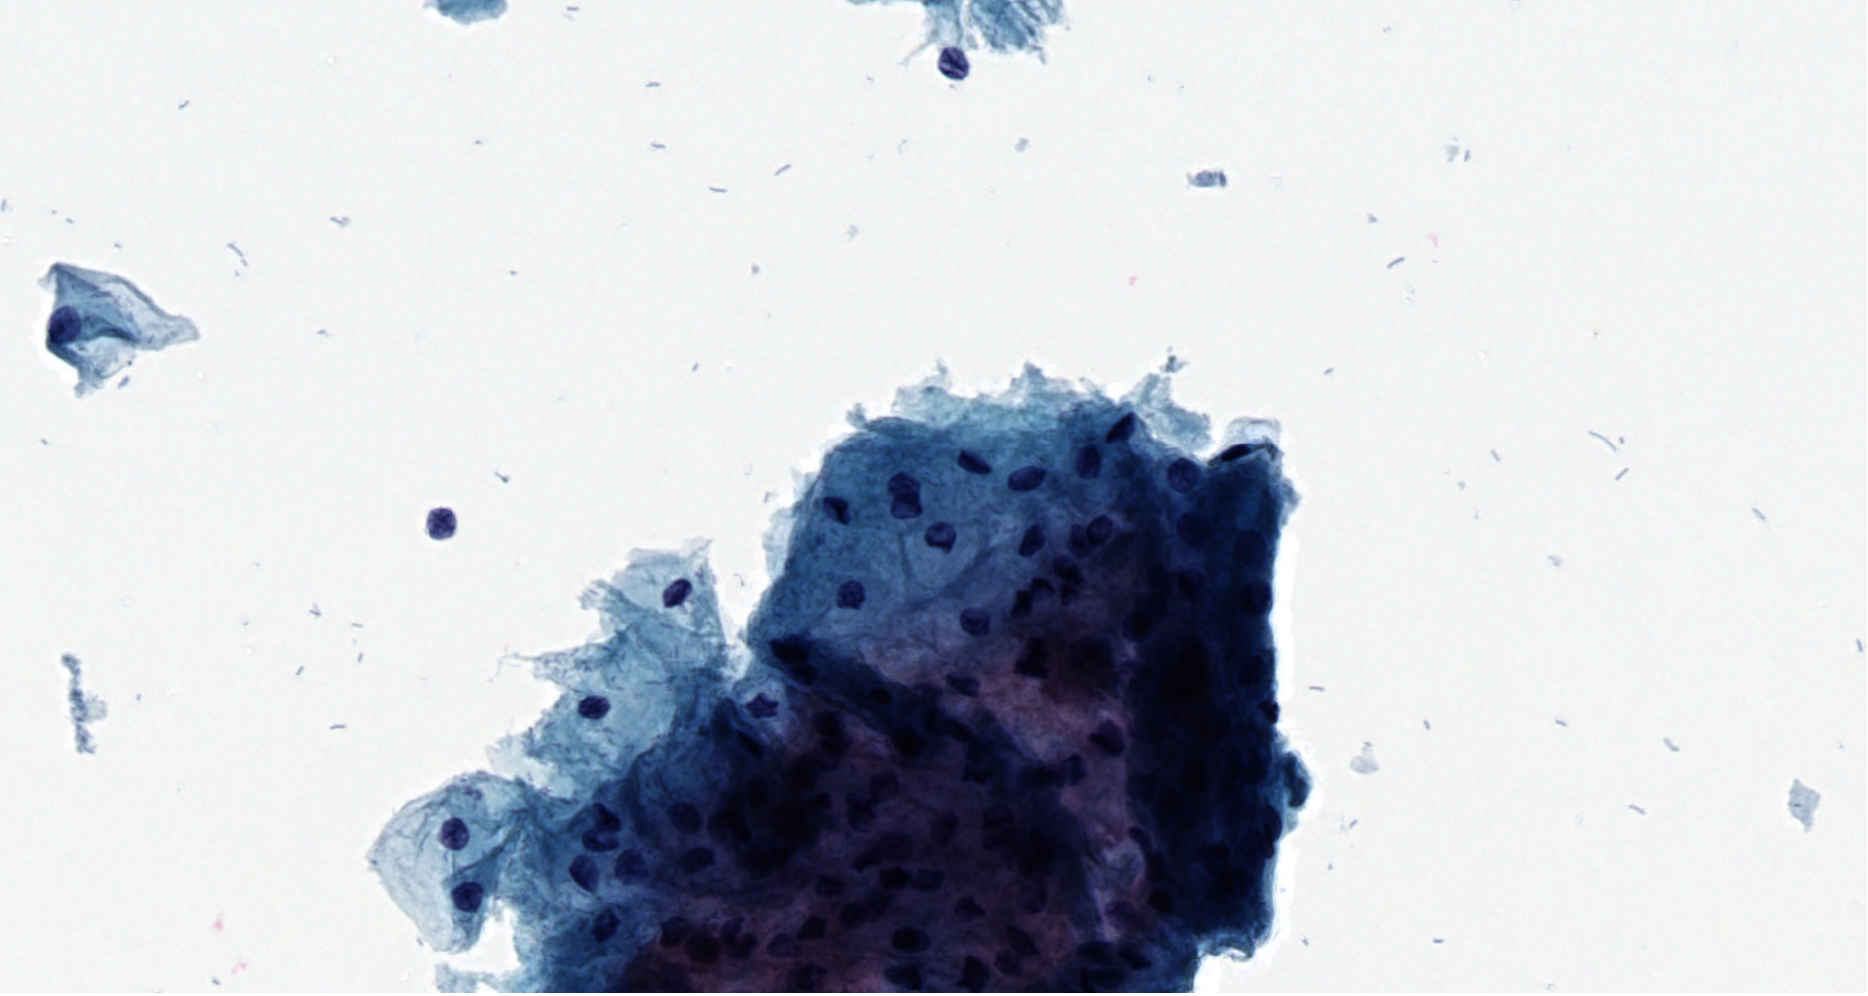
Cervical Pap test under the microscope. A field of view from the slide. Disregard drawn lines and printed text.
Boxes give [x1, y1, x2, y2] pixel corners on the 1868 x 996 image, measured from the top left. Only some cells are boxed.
- [357, 524, 731, 959]: intermediate squamous cell(s)